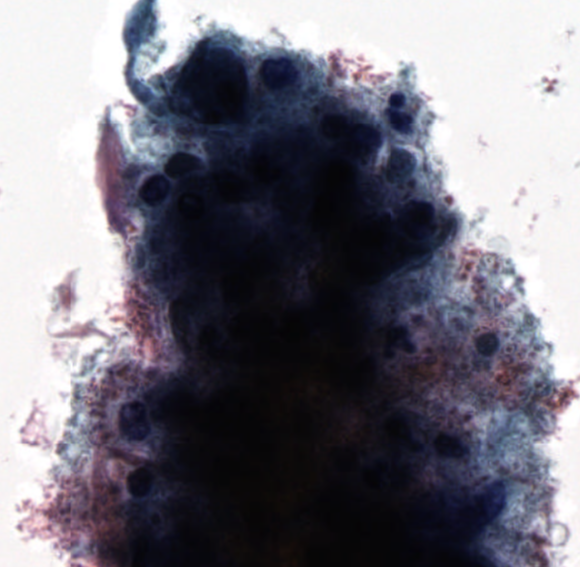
Cervical cytology, Papanicolaou stain.
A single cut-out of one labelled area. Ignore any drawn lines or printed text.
Read as squamous cell carcinoma.